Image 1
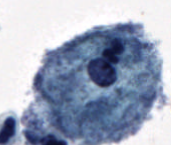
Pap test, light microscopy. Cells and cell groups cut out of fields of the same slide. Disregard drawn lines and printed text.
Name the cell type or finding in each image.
Read as intermediate squamous cell(s).
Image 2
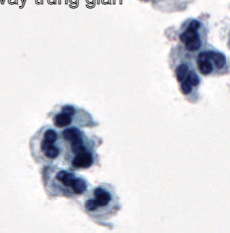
This shows neutrophil(s).
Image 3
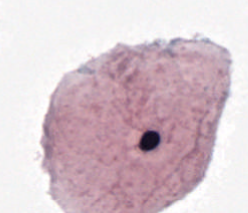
Interpretation: superficial squamous cell(s).
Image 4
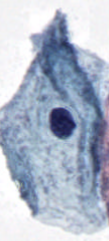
Intermediate squamous cell(s). Category: normal cellular component.
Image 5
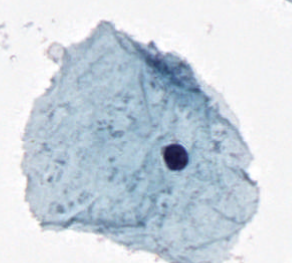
This shows intermediate squamous cell(s).